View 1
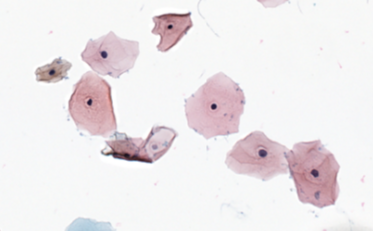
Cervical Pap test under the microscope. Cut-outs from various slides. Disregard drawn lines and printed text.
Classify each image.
Seen here: superficial squamous cell(s) (category: normal cellular component).
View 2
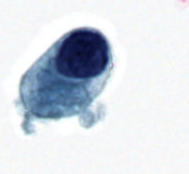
This shows parabasal cell(s).
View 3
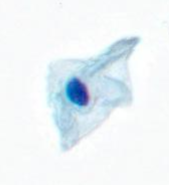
Seen here: ASC-US (category: epithelial cell abnormality, squamous).
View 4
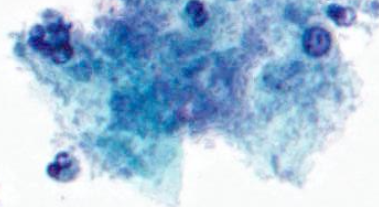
Interpretation: Gardnerella vaginalis.
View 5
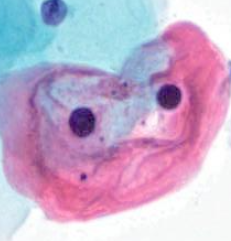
The finding here is ASC-US.
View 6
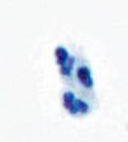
Interpretation: polymorphonuclear neutrophil(s).